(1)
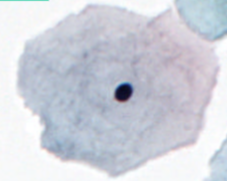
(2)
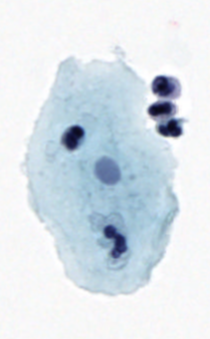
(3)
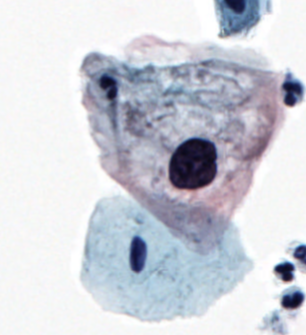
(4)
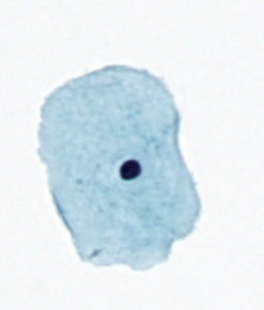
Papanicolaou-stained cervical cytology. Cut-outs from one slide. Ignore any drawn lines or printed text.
Image 1: superficial squamous cell(s)
Image 2: superficial squamous cell(s)
Image 3: LSIL
Image 4: superficial squamous cell(s)